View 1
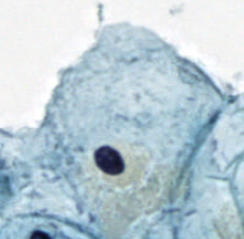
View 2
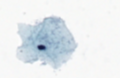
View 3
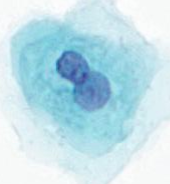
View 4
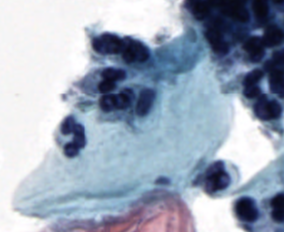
Cervical cytology, Papanicolaou stain.
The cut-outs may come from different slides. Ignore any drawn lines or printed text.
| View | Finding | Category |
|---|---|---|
| 1 | intermediate squamous cell(s) | normal cellular component |
| 2 | superficial squamous cell(s) | normal cellular component |
| 3 | intermediate squamous cell(s) | normal cellular component |
| 4 | superficial squamous cell(s) | normal cellular component |